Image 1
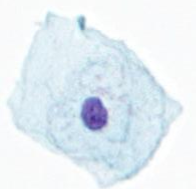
Gynecologic cytology (Pap test).
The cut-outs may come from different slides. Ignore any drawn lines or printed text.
Intermediate squamous cell(s).
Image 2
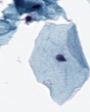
Intermediate squamous cell(s).